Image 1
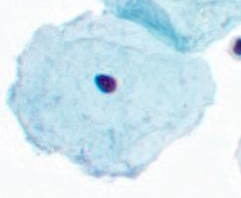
Gynecologic cytology (Pap test).
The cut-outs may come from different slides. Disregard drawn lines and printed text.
{"finding": "superficial squamous cell(s)", "category": "normal cellular component"}
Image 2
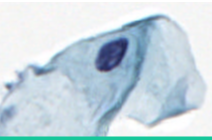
{"finding": "intermediate squamous cell(s)", "category": "normal cellular component"}
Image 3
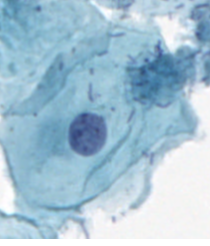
{"finding": "intermediate squamous cell(s)", "category": "normal cellular component"}
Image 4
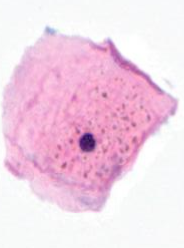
{"finding": "superficial squamous cell(s)", "category": "normal cellular component"}
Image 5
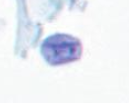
{"finding": "lymphocyte(s)"}
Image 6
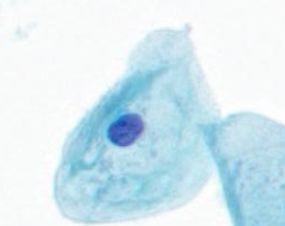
{"finding": "intermediate squamous cell(s)", "category": "normal cellular component"}
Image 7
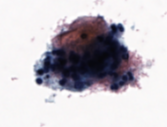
{"finding": "Gardnerella vaginalis", "category": "organism"}
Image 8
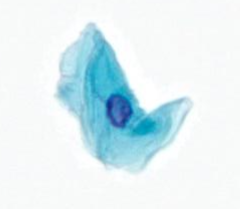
{"finding": "intermediate squamous cell(s)", "category": "normal cellular component"}